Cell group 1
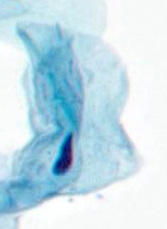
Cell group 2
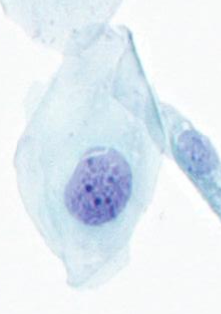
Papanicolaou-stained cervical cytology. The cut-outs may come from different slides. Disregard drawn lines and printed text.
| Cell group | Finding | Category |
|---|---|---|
| 1 | superficial squamous cell(s) | normal cellular component |
| 2 | low-grade squamous intraepithelial lesion (LSIL) | epithelial cell abnormality, squamous |